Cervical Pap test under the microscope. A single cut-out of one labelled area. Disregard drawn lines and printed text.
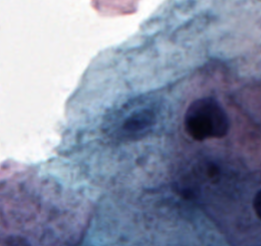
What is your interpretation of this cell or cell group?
The finding here is Trichomonas vaginalis.